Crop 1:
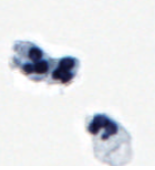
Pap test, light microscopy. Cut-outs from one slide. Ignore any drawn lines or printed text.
Finding: neutrophil(s)
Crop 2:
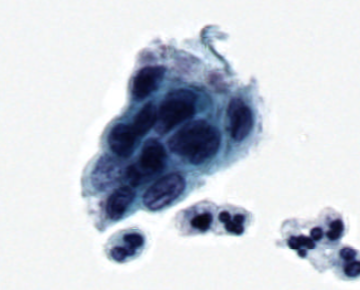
Finding: ASC-H
Category: epithelial cell abnormality, squamous
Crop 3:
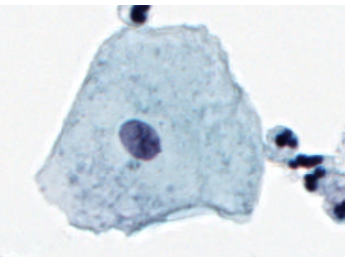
Finding: intermediate squamous cell(s)
Category: normal cellular component
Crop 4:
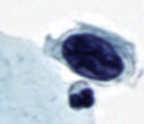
Finding: HSIL
Category: epithelial cell abnormality, squamous
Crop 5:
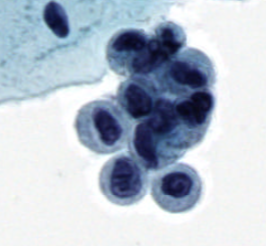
Finding: ASC-H
Category: epithelial cell abnormality, squamous
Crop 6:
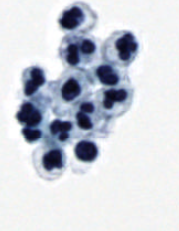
Finding: neutrophil(s)